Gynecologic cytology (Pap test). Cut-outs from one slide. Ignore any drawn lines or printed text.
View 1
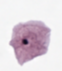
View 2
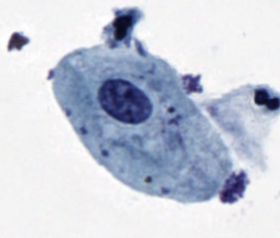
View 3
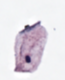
{"view_1": "superficial squamous cell(s)", "view_2": "ASC-US", "view_3": "superficial squamous cell(s)"}